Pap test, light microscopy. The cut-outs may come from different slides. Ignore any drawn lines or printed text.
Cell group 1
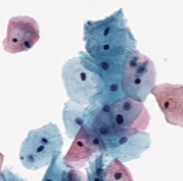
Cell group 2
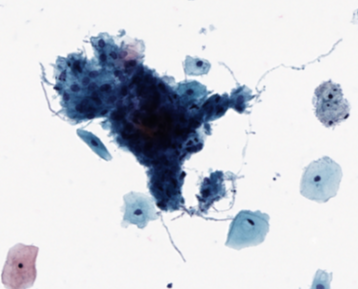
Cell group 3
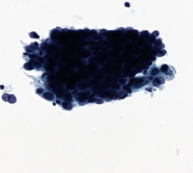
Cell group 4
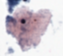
Cell group 1: intermediate squamous cell(s)
Cell group 2: Candida spp.
Cell group 3: high-grade squamous intraepithelial lesion (HSIL)
Cell group 4: shift in flora suggestive of bacterial vaginosis